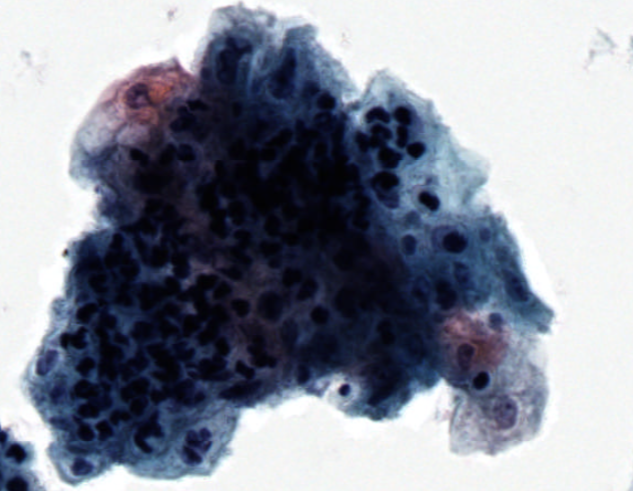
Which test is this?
Pap test, light microscopy.
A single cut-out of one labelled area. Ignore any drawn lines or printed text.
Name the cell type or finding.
The finding here is neutrophil(s).